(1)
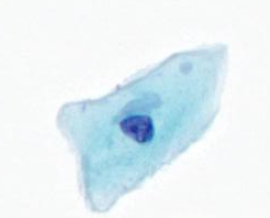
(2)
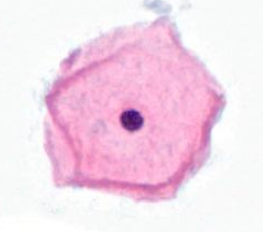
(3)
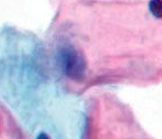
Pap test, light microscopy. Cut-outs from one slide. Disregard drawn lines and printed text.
Image 1: intermediate squamous cell(s)
Image 2: superficial squamous cell(s)
Image 3: Trichomonas vaginalis